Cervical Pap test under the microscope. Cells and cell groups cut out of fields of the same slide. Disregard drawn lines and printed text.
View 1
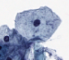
Seen here: Gardnerella vaginalis (category: organism).
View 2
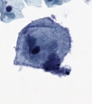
Read as Gardnerella vaginalis.
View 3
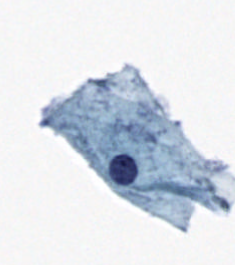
This shows intermediate squamous cell(s).
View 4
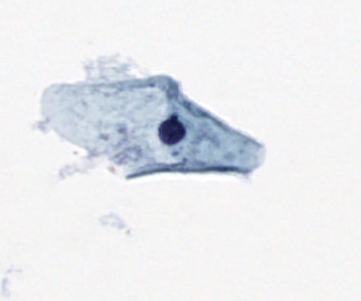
Read as intermediate squamous cell(s).
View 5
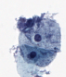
Seen here: Gardnerella vaginalis (category: organism).
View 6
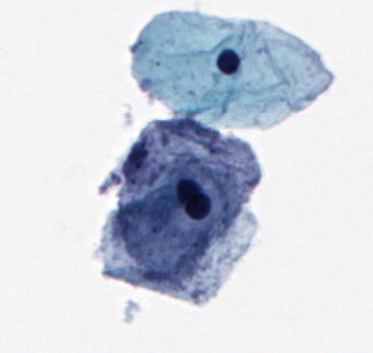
Gardnerella vaginalis.